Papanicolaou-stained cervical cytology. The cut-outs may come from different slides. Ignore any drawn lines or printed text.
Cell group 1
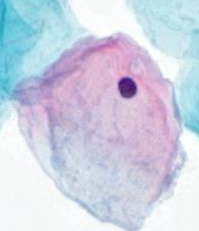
{"finding": "superficial squamous cell(s)", "category": "normal cellular component"}
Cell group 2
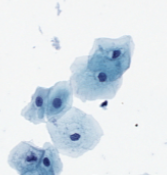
{"finding": "intermediate squamous cell(s)", "category": "normal cellular component"}
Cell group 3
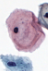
{"finding": "superficial squamous cell(s)", "category": "normal cellular component"}
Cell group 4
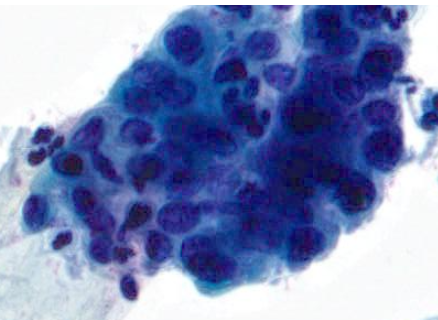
{"finding": "HSIL", "category": "epithelial cell abnormality, squamous"}
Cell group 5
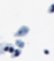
{"finding": "Trichomonas vaginalis", "category": "organism"}
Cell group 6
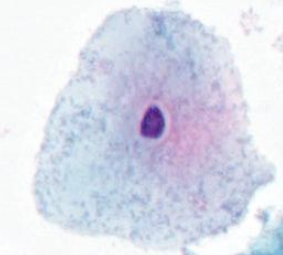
{"finding": "superficial squamous cell(s)", "category": "normal cellular component"}
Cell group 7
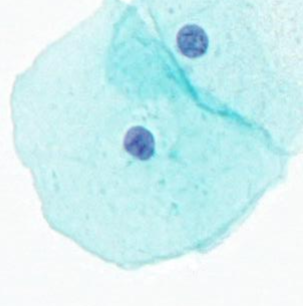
{"finding": "intermediate squamous cell(s)", "category": "normal cellular component"}
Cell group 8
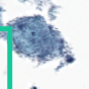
{"finding": "Gardnerella vaginalis", "category": "organism"}